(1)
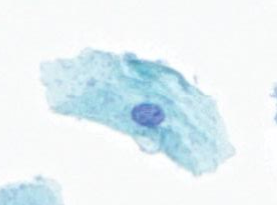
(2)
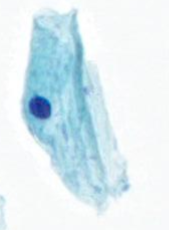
Pap test, light microscopy.
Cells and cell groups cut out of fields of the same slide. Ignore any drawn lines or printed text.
Image 1: intermediate squamous cell(s)
Image 2: superficial squamous cell(s)